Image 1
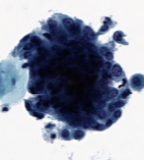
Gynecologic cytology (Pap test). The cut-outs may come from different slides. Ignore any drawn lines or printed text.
{"finding": "ASC-H", "category": "epithelial cell abnormality, squamous"}
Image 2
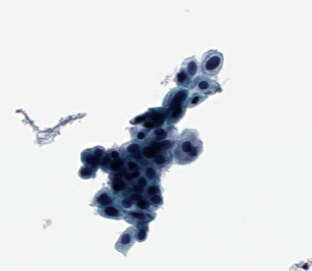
{"finding": "ASC-H", "category": "epithelial cell abnormality, squamous"}
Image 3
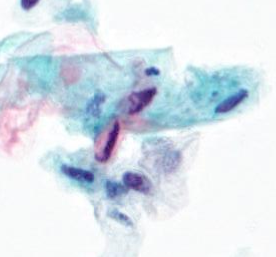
{"finding": "ASC-US", "category": "epithelial cell abnormality, squamous"}
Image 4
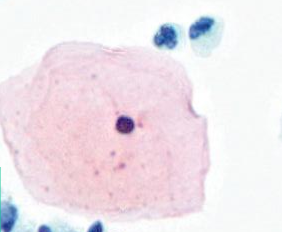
{"finding": "superficial squamous cell(s)", "category": "normal cellular component"}
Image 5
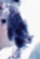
{"finding": "endocervical cell(s)", "category": "normal cellular component"}